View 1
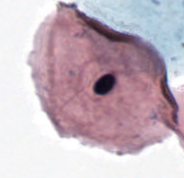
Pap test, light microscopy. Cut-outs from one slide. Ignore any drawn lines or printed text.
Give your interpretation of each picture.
Seen here: superficial squamous cell(s) (category: normal cellular component).
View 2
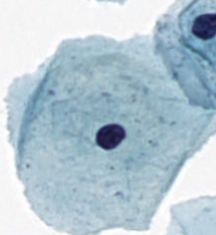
Superficial squamous cell(s).
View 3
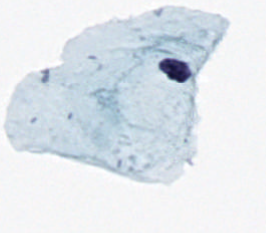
Interpretation: superficial squamous cell(s).
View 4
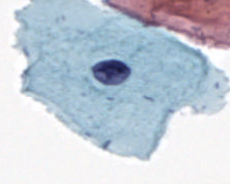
This shows intermediate squamous cell(s).
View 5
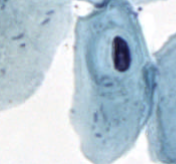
Superficial squamous cell(s).